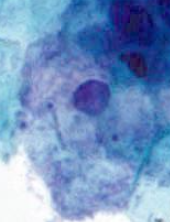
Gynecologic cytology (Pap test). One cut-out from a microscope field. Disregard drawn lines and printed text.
Read as shift in flora suggestive of bacterial vaginosis.